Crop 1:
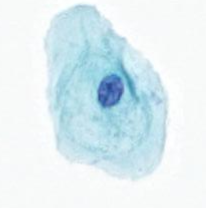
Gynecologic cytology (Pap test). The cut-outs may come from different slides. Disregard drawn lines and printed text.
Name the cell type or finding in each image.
Read as intermediate squamous cell(s).
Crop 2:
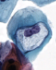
LSIL.
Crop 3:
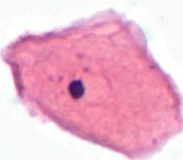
Superficial squamous cell(s). Category: normal cellular component.
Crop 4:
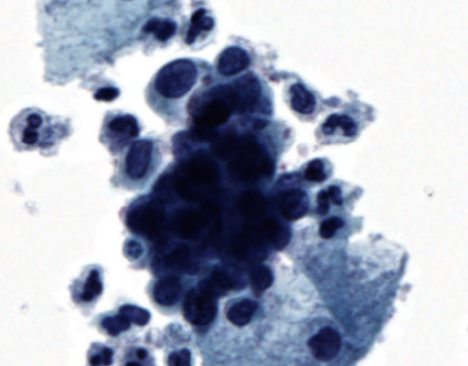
Interpretation: atypical squamous cells, cannot exclude HSIL (ASC-H).